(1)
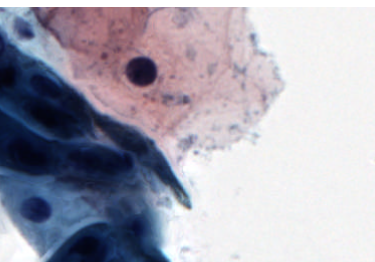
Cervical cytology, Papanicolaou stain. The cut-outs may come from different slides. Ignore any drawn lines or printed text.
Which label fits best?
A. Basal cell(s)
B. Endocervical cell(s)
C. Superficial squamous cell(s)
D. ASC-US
C. Superficial squamous cell(s)
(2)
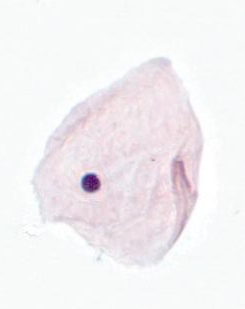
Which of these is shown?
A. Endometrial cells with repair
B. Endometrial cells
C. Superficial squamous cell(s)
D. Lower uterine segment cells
C. Superficial squamous cell(s)
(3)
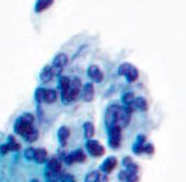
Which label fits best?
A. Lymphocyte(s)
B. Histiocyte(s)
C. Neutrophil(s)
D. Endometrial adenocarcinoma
C. Neutrophil(s)